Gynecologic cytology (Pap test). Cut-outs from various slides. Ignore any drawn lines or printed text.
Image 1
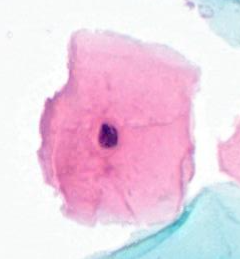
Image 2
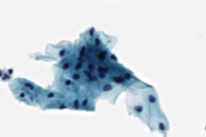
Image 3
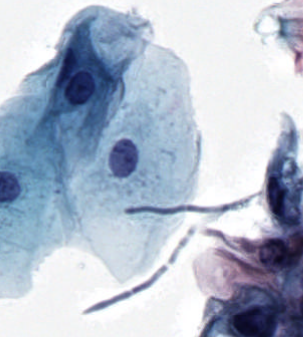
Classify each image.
Image 1: superficial squamous cell(s)
Image 2: intermediate squamous cell(s)
Image 3: fungal organisms morphologically consistent with Candida spp.